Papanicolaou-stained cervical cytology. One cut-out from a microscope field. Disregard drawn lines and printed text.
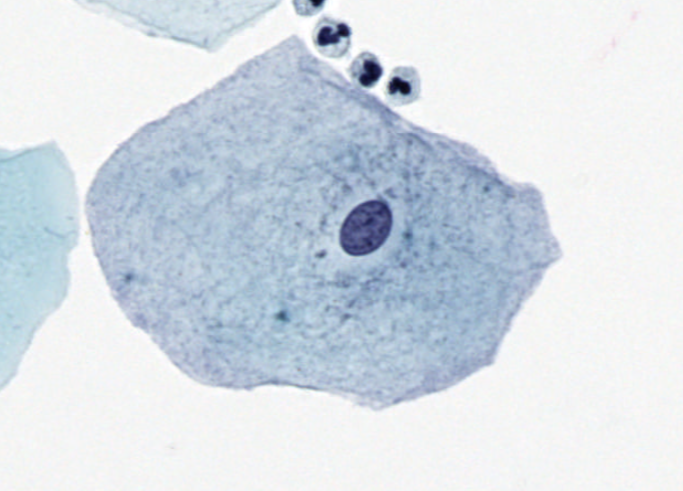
Intermediate squamous cell(s).